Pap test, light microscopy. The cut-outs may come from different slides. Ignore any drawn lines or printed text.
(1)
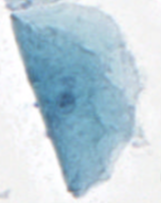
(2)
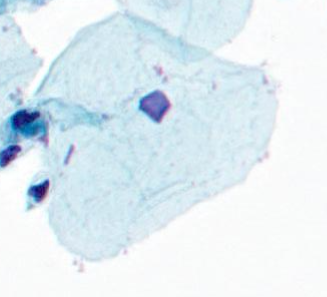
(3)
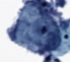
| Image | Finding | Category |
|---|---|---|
| 1 | superficial squamous cell(s) | normal cellular component |
| 2 | intermediate squamous cell(s) | normal cellular component |
| 3 | shift in flora suggestive of bacterial vaginosis | organism |